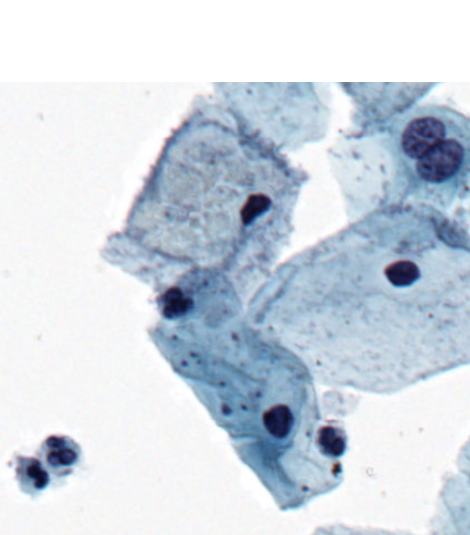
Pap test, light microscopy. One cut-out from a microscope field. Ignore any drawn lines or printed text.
This shows intermediate squamous cell(s).